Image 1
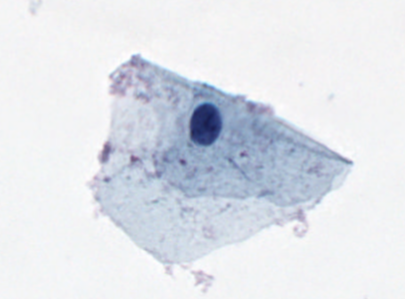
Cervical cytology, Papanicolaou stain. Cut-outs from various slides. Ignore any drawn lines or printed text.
The finding here is intermediate squamous cell(s).
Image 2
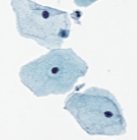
The finding here is intermediate squamous cell(s).
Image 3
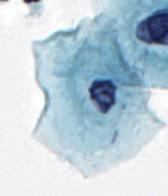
Intermediate squamous cell(s). Category: normal cellular component.
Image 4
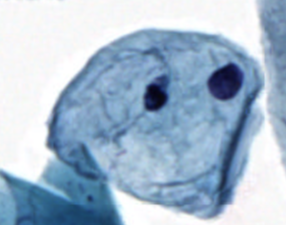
Intermediate squamous cell(s). Category: normal cellular component.
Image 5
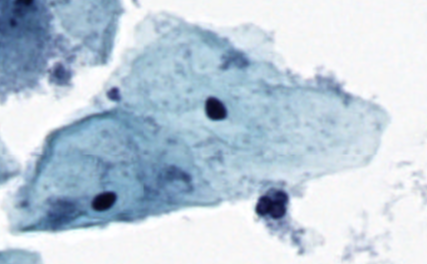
Interpretation: superficial squamous cell(s).